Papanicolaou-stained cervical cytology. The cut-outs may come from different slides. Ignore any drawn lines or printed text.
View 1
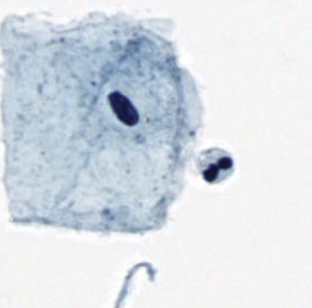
The finding here is superficial squamous cell(s).
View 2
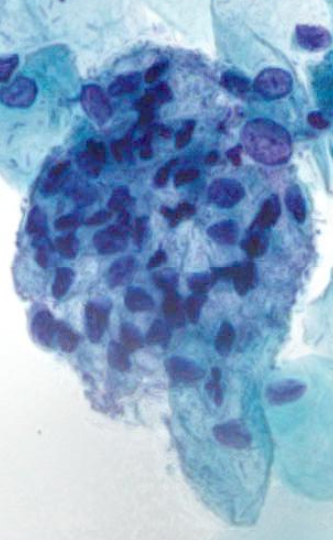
The finding here is endocervical cell(s).
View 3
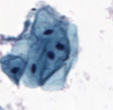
This shows intermediate squamous cell(s).
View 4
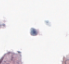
Interpretation: Trichomonas vaginalis.
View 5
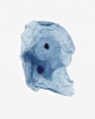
Intermediate squamous cell(s).
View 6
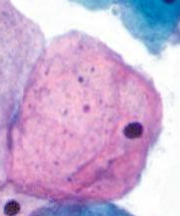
The finding here is superficial squamous cell(s).
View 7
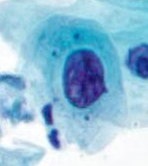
HSIL.
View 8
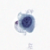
Seen here: atypical squamous cells, cannot exclude HSIL (ASC-H) (category: epithelial cell abnormality, squamous).